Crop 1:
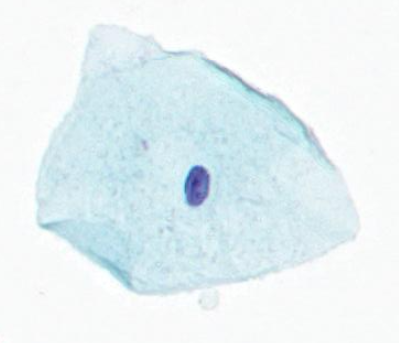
Cervical cytology, Papanicolaou stain.
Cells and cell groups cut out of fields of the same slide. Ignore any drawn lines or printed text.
{"finding": "intermediate squamous cell(s)", "category": "normal cellular component"}
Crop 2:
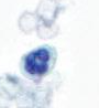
{"finding": "neutrophil(s)"}
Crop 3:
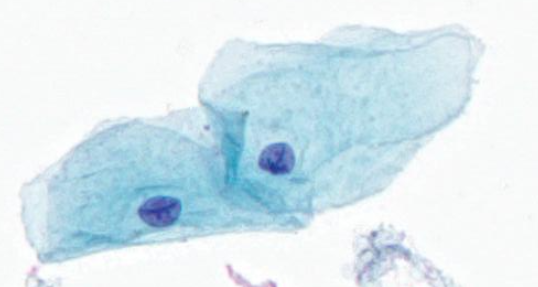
{"finding": "intermediate squamous cell(s)", "category": "normal cellular component"}